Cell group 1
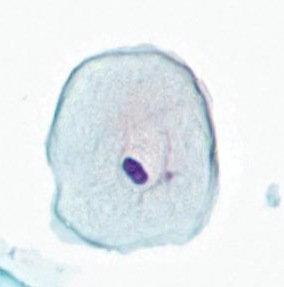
Pap test, light microscopy.
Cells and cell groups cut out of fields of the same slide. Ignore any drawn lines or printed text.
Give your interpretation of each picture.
Seen here: superficial squamous cell(s) (category: normal cellular component).
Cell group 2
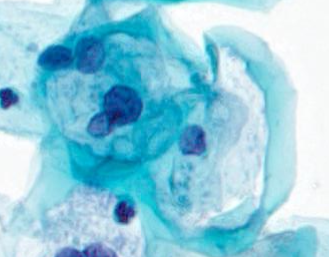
Seen here: LSIL (category: epithelial cell abnormality, squamous).